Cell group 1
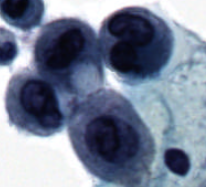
Gynecologic cytology (Pap test).
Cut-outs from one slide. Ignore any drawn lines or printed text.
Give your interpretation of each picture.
Read as HSIL.
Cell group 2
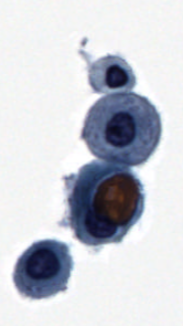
HSIL. Category: epithelial cell abnormality, squamous.
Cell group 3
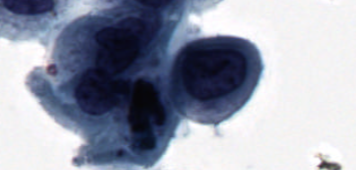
HSIL. Category: epithelial cell abnormality, squamous.
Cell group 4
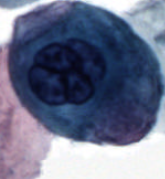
Seen here: HSIL (category: epithelial cell abnormality, squamous).
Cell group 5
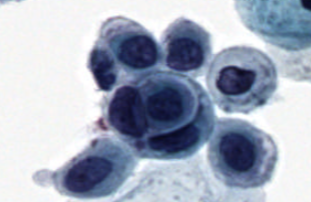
Read as HSIL.